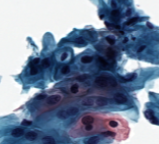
Pap test, light microscopy.
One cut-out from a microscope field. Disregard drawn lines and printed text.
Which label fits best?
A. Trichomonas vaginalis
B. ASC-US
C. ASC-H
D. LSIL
D. LSIL